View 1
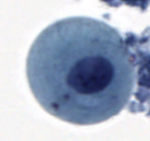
Papanicolaou-stained cervical cytology.
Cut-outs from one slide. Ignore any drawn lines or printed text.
Finding: parabasal cell(s)
Category: normal cellular component
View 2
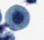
Finding: parabasal cell(s)
Category: normal cellular component
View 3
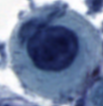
Finding: squamous cell(s) with repair
Category: non-neoplastic finding